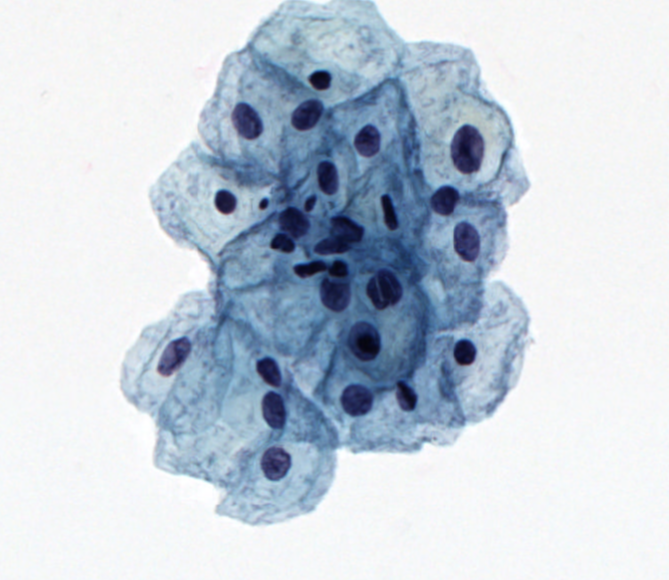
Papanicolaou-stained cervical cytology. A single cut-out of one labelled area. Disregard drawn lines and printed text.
Interpretation: atypical squamous cells of undetermined significance (ASC-US).